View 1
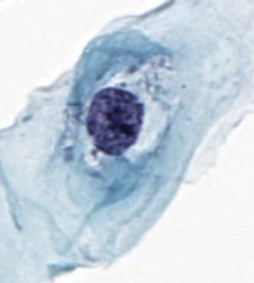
Papanicolaou-stained cervical cytology.
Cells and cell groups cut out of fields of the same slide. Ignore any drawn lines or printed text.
Interpretation: LSIL.
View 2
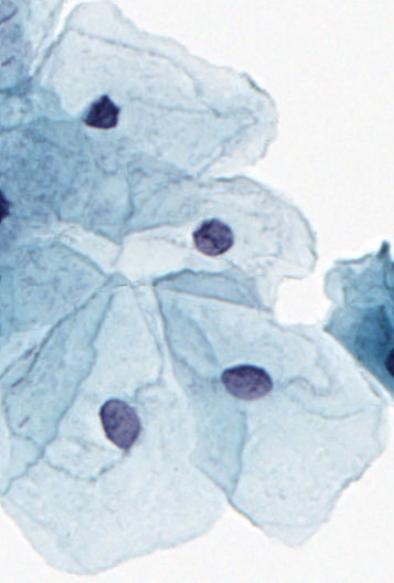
This shows intermediate squamous cell(s).
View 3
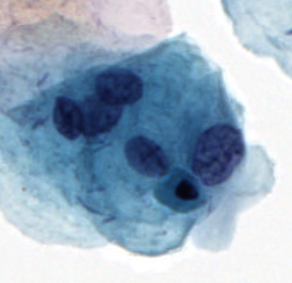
LSIL. Category: epithelial cell abnormality, squamous.
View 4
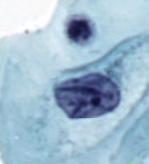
Interpretation: LSIL.
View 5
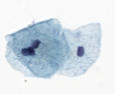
Interpretation: intermediate squamous cell(s).
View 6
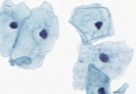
Seen here: intermediate squamous cell(s) (category: normal cellular component).